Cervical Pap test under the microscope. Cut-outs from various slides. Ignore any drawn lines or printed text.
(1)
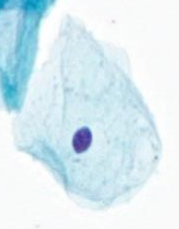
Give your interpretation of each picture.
Intermediate squamous cell(s).
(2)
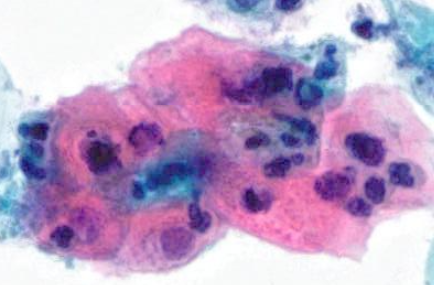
Seen here: keratotic change (category: non-neoplastic finding).